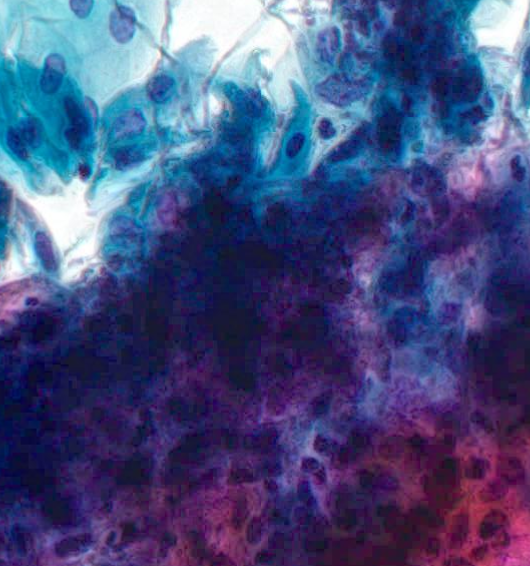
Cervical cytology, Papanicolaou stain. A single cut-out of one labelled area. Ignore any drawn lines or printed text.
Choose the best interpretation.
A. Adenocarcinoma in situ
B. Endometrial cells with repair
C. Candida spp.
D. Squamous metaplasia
C. Candida spp.